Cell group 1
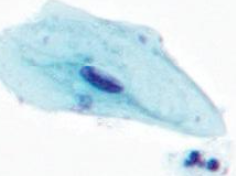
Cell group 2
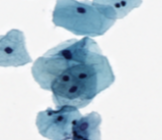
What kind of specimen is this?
Gynecologic cytology (Pap test).
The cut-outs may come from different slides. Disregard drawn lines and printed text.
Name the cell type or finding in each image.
Cell group 1: superficial squamous cell(s)
Cell group 2: intermediate squamous cell(s)